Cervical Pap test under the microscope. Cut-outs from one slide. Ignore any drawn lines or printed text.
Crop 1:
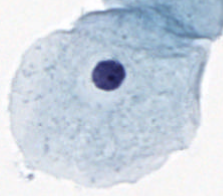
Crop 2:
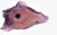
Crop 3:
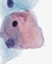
Crop 1: intermediate squamous cell(s)
Crop 2: superficial squamous cell(s)
Crop 3: superficial squamous cell(s)